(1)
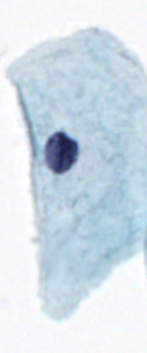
Gynecologic cytology (Pap test).
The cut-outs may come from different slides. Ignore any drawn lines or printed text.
Finding: intermediate squamous cell(s)
Category: normal cellular component
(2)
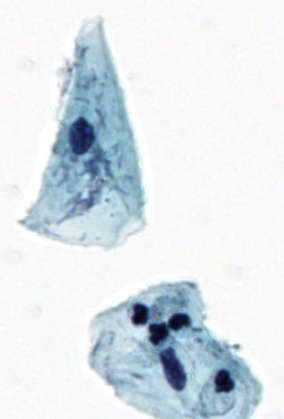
Finding: intermediate squamous cell(s)
Category: normal cellular component
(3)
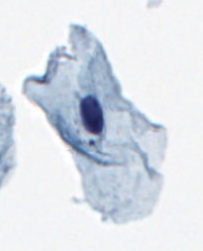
Finding: superficial squamous cell(s)
Category: normal cellular component